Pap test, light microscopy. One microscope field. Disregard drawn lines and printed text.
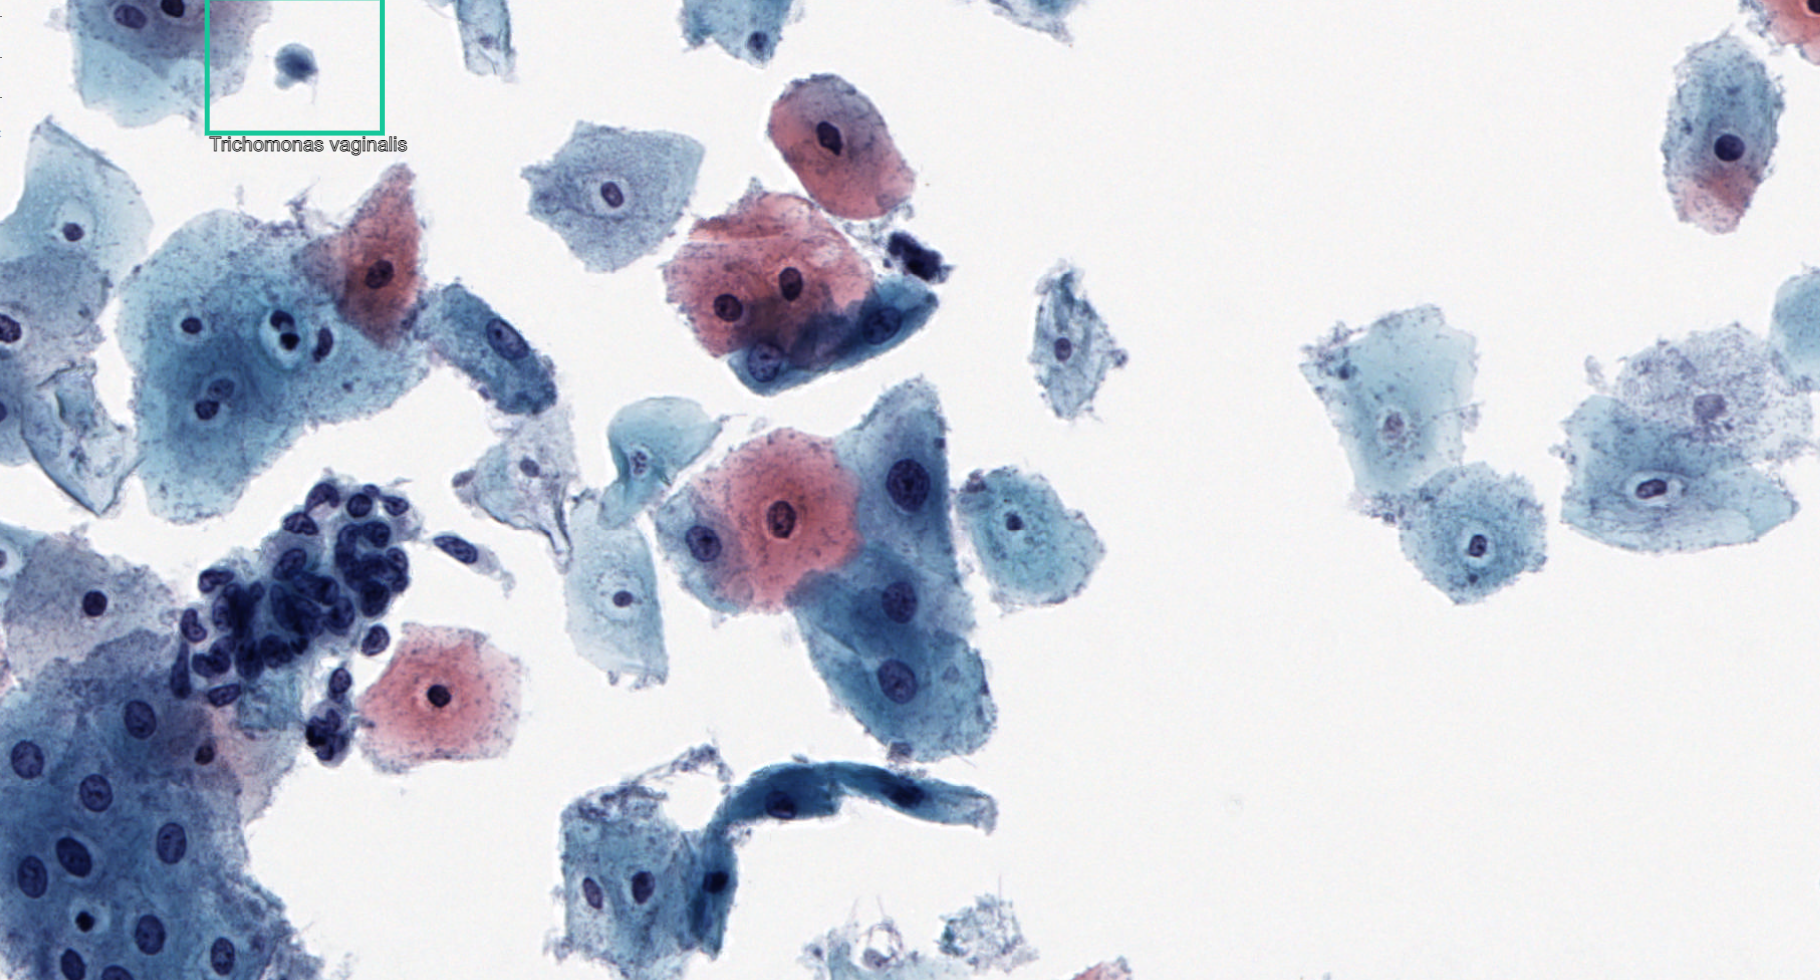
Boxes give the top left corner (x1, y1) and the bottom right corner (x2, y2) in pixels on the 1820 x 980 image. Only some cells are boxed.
1. Trichomonas vaginalis: x1=207, y1=0, x2=382, y2=133
2. Squamous cell(s) with a perinuclear halo: x1=480, y1=83, x2=739, y2=298
3. Squamous cell(s) with a perinuclear halo: x1=1360, y1=429, x2=1602, y2=645